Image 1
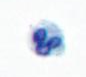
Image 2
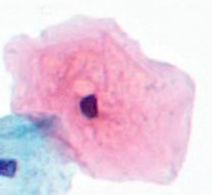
Papanicolaou-stained cervical cytology.
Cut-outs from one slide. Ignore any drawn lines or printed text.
{"image_1": "neutrophil(s)", "image_2": "superficial squamous cell(s)"}